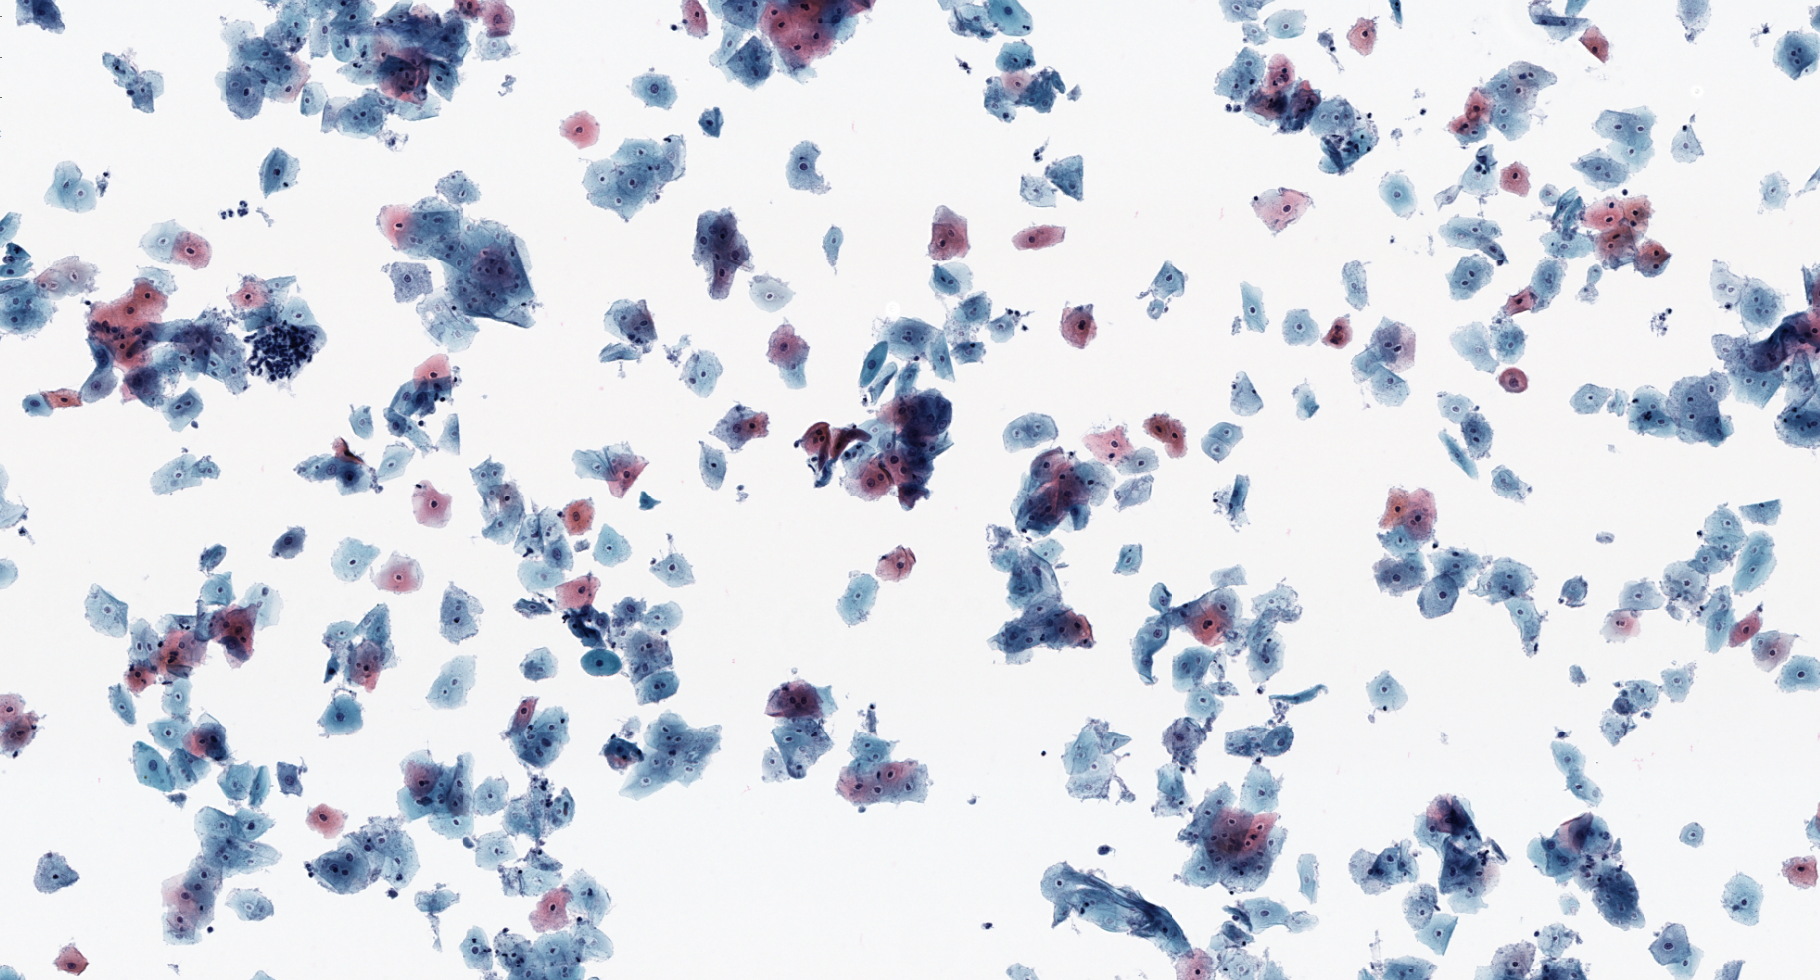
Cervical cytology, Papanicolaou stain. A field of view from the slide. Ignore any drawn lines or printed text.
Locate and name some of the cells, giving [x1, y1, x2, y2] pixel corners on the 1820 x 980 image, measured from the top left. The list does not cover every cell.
- [335, 531, 463, 621]: squamous cell(s) with a perinuclear halo
- [547, 109, 735, 249]: squamous cell(s) with a perinuclear halo
- [724, 258, 818, 334]: squamous cell(s) with a perinuclear halo
- [1160, 392, 1285, 484]: squamous cell(s) with a perinuclear halo
- [1201, 142, 1364, 283]: squamous cell(s) with a perinuclear halo
- [1303, 612, 1470, 772]: squamous cell(s) with a perinuclear halo